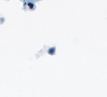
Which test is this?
Gynecologic cytology (Pap test).
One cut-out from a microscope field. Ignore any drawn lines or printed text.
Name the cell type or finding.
Read as Trichomonas vaginalis.